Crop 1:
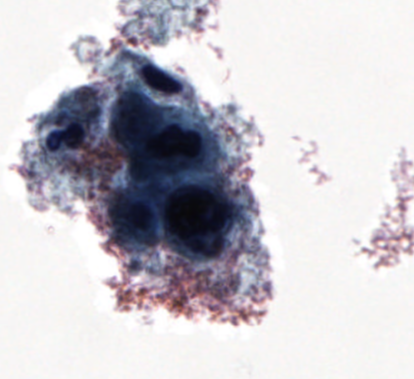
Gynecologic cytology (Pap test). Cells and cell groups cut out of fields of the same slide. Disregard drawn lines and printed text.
Finding: squamous cell carcinoma (SCC)
Category: epithelial cell abnormality, squamous
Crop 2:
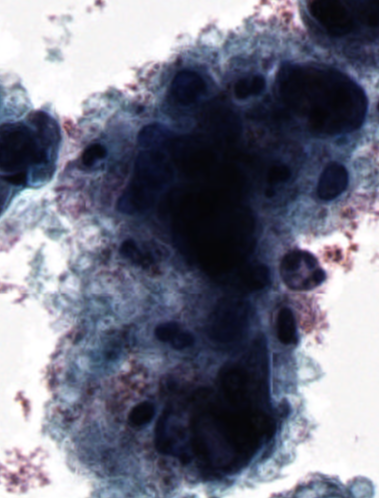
Finding: squamous cell carcinoma (SCC)
Category: epithelial cell abnormality, squamous
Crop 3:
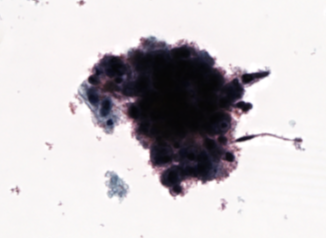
Finding: squamous cell carcinoma (SCC)
Category: epithelial cell abnormality, squamous